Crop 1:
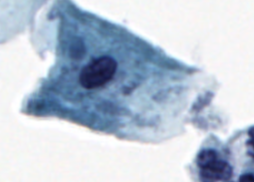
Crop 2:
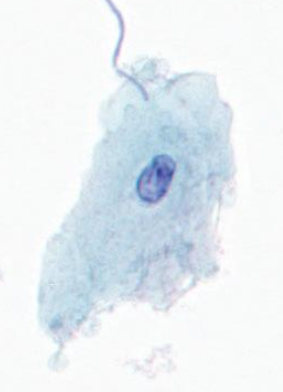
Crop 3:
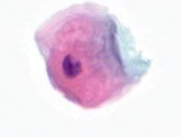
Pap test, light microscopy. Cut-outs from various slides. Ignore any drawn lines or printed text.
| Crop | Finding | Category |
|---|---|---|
| 1 | shift in flora suggestive of bacterial vaginosis | organism |
| 2 | intermediate squamous cell(s) | normal cellular component |
| 3 | superficial squamous cell(s) | normal cellular component |